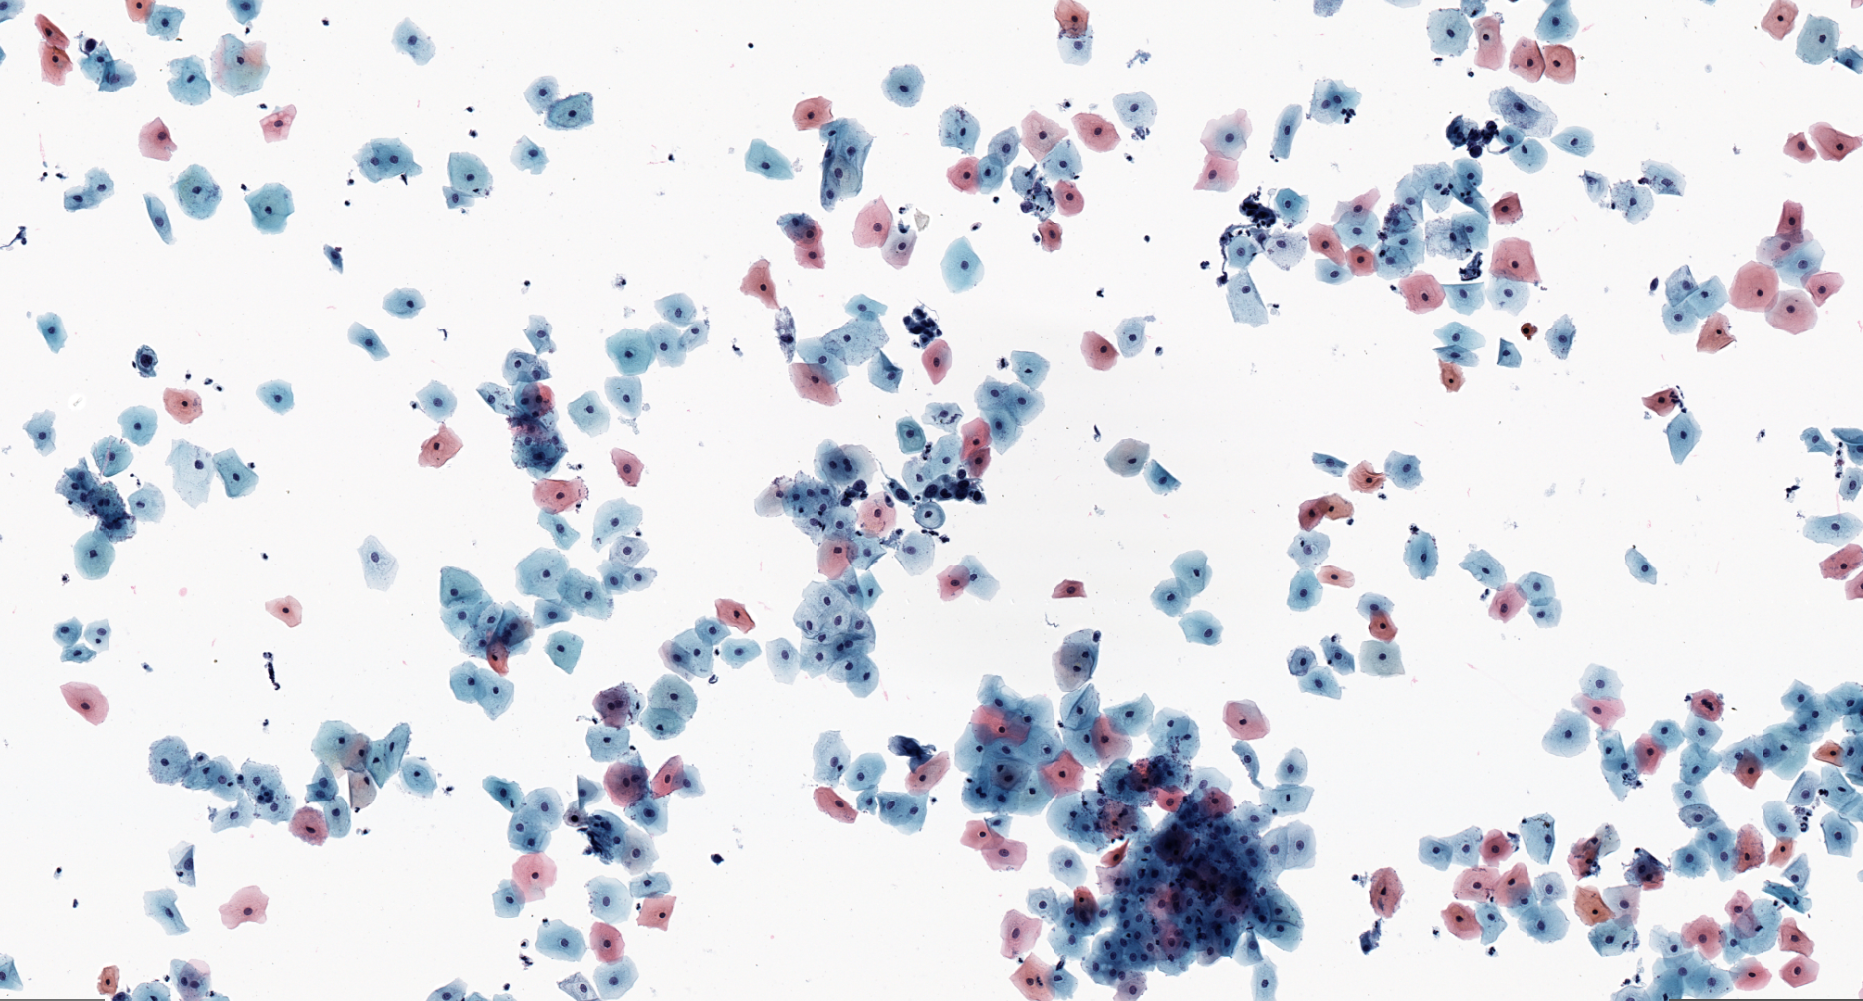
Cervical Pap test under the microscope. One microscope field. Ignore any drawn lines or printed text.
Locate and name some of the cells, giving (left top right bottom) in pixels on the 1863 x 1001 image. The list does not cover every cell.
- (1230 188 1284 233): endocervical glandular cell(s)